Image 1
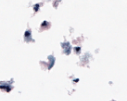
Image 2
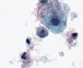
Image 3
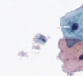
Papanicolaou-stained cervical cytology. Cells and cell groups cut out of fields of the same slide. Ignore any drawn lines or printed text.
Image 1: Trichomonas vaginalis
Image 2: Trichomonas vaginalis
Image 3: Trichomonas vaginalis